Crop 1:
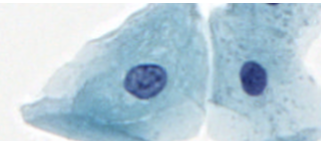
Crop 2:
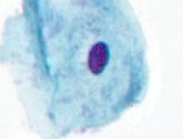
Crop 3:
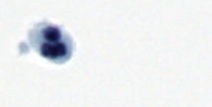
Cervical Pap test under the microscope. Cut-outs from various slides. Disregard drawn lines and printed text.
Crop 1: intermediate squamous cell(s)
Crop 2: superficial squamous cell(s)
Crop 3: neutrophil(s)